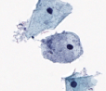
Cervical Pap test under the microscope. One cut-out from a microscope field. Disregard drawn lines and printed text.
Finding: Gardnerella vaginalis
Category: organism